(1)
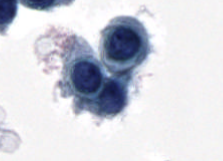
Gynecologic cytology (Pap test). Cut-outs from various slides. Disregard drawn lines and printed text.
Seen here: HSIL (category: epithelial cell abnormality, squamous).
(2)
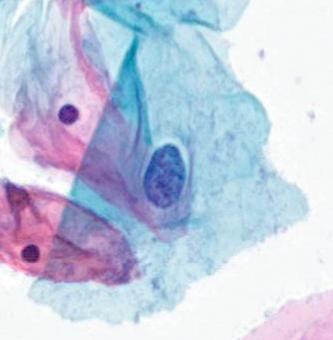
Intermediate squamous cell(s).
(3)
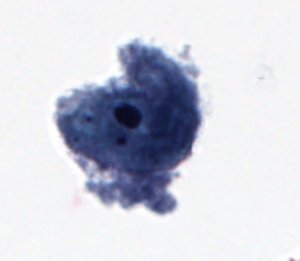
This shows Gardnerella vaginalis.
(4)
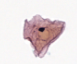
Interpretation: superficial squamous cell(s).
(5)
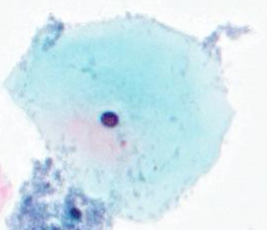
Superficial squamous cell(s).
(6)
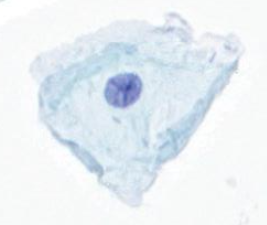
The finding here is intermediate squamous cell(s).
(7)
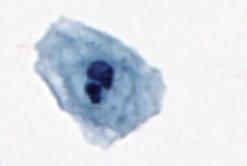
Read as intermediate squamous cell(s).
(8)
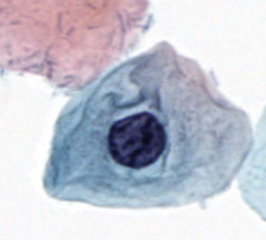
ASC-US. Category: epithelial cell abnormality, squamous.